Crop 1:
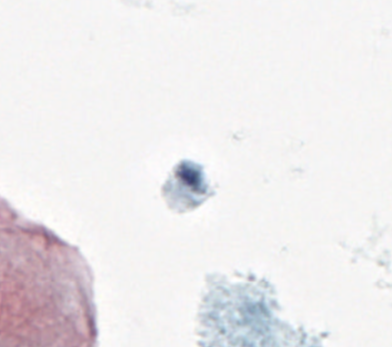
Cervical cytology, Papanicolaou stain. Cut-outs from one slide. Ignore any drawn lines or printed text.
Finding: Trichomonas vaginalis
Category: organism
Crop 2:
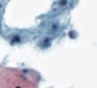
Finding: Trichomonas vaginalis
Category: organism
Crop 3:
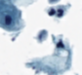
Finding: Trichomonas vaginalis
Category: organism
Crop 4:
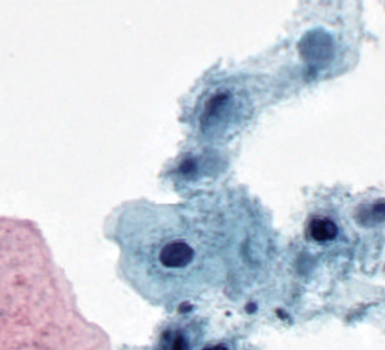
Finding: Trichomonas vaginalis
Category: organism
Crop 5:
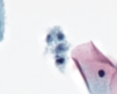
Finding: Trichomonas vaginalis
Category: organism